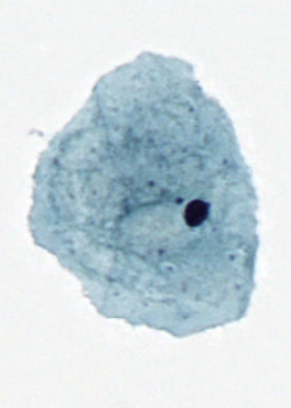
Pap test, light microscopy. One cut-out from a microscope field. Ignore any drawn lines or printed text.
Read as intermediate squamous cell(s).